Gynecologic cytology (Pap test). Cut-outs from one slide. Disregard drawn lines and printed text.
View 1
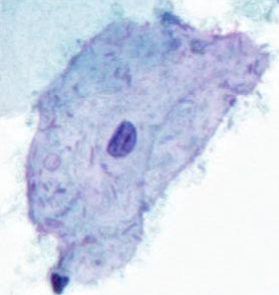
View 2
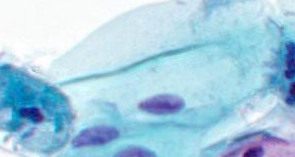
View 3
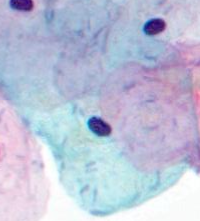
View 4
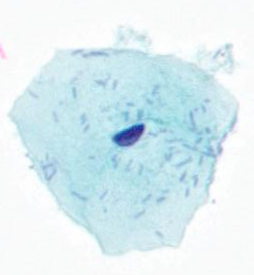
View 1: Gardnerella vaginalis
View 2: intermediate squamous cell(s)
View 3: superficial squamous cell(s)
View 4: superficial squamous cell(s)